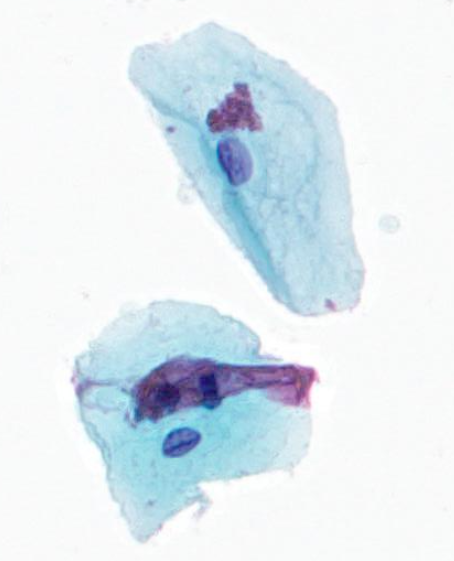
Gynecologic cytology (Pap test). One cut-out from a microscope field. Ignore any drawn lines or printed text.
Intermediate squamous cell(s).